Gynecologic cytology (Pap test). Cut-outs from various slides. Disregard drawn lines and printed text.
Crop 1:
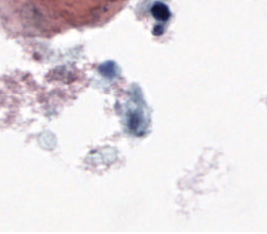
{"finding": "Trichomonas vaginalis", "category": "organism"}
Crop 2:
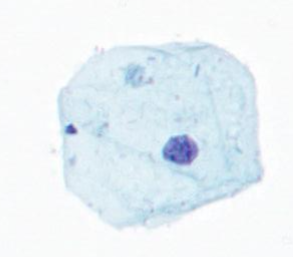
{"finding": "intermediate squamous cell(s)", "category": "normal cellular component"}
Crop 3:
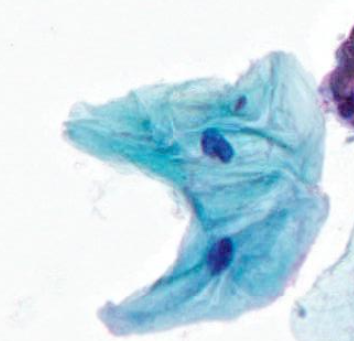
{"finding": "superficial squamous cell(s)", "category": "normal cellular component"}